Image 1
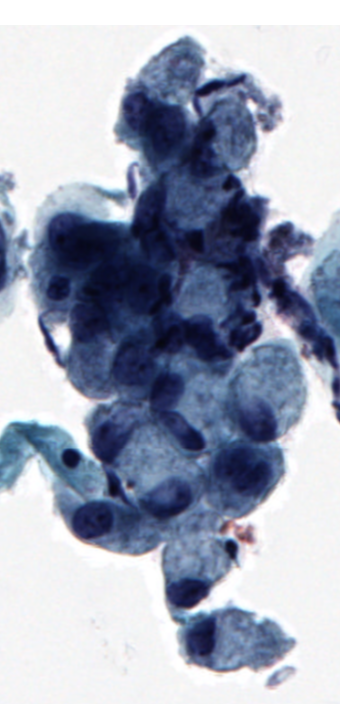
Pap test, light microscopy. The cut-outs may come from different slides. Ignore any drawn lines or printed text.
The finding here is endocervical glandular cell(s).
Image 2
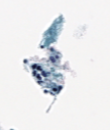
This shows polymorphonuclear neutrophil(s).
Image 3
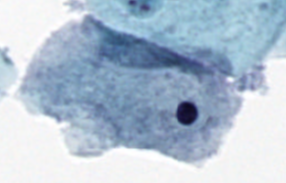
Shift in flora suggestive of bacterial vaginosis.
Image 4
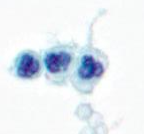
Interpretation: polymorphonuclear neutrophil(s).
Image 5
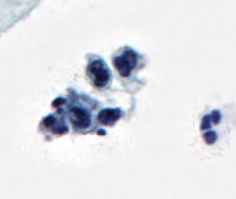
Polymorphonuclear neutrophil(s).